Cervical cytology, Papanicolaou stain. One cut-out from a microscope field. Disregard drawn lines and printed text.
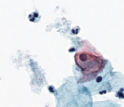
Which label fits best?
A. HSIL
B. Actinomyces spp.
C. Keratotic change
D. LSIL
C. Keratotic change